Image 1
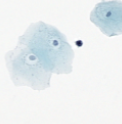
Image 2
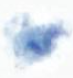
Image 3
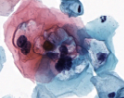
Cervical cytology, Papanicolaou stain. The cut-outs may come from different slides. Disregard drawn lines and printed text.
Image 1: superficial squamous cell(s)
Image 2: Trichomonas vaginalis
Image 3: LSIL